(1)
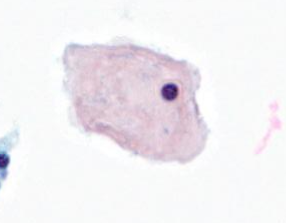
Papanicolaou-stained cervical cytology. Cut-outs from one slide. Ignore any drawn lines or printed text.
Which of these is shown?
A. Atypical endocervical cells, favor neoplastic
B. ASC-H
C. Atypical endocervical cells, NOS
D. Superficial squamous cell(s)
D. Superficial squamous cell(s)
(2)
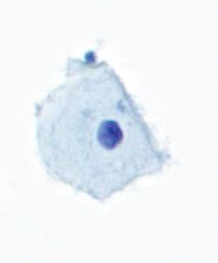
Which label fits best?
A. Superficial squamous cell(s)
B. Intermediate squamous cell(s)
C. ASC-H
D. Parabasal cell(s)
B. Intermediate squamous cell(s)